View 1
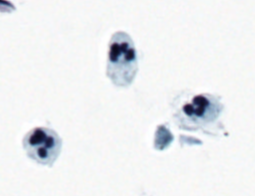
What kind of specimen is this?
Gynecologic cytology (Pap test).
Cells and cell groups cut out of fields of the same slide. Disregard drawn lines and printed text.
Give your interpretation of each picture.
Polymorphonuclear neutrophil(s).
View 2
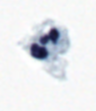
Polymorphonuclear neutrophil(s).